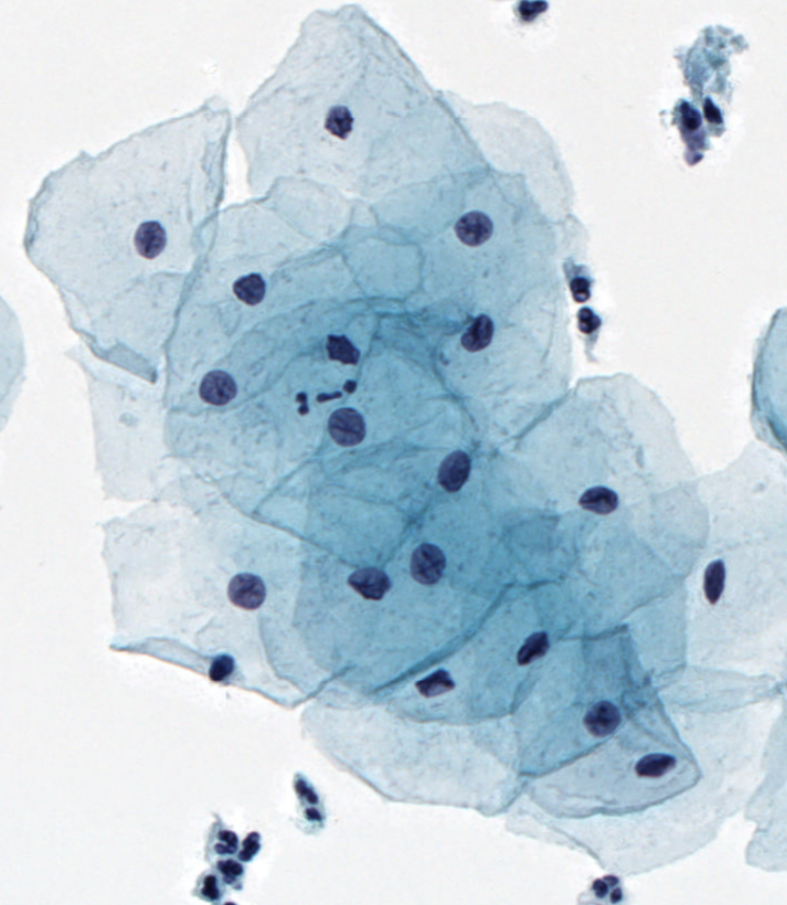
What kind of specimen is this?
Cervical cytology, Papanicolaou stain.
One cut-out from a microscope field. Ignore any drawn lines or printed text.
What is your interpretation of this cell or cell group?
Intermediate squamous cell(s). Category: normal cellular component.